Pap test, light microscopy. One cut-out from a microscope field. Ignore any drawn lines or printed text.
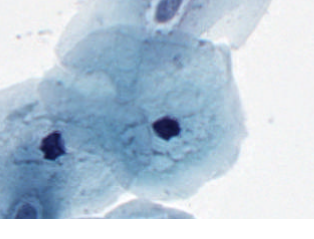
Interpretation: superficial squamous cell(s).